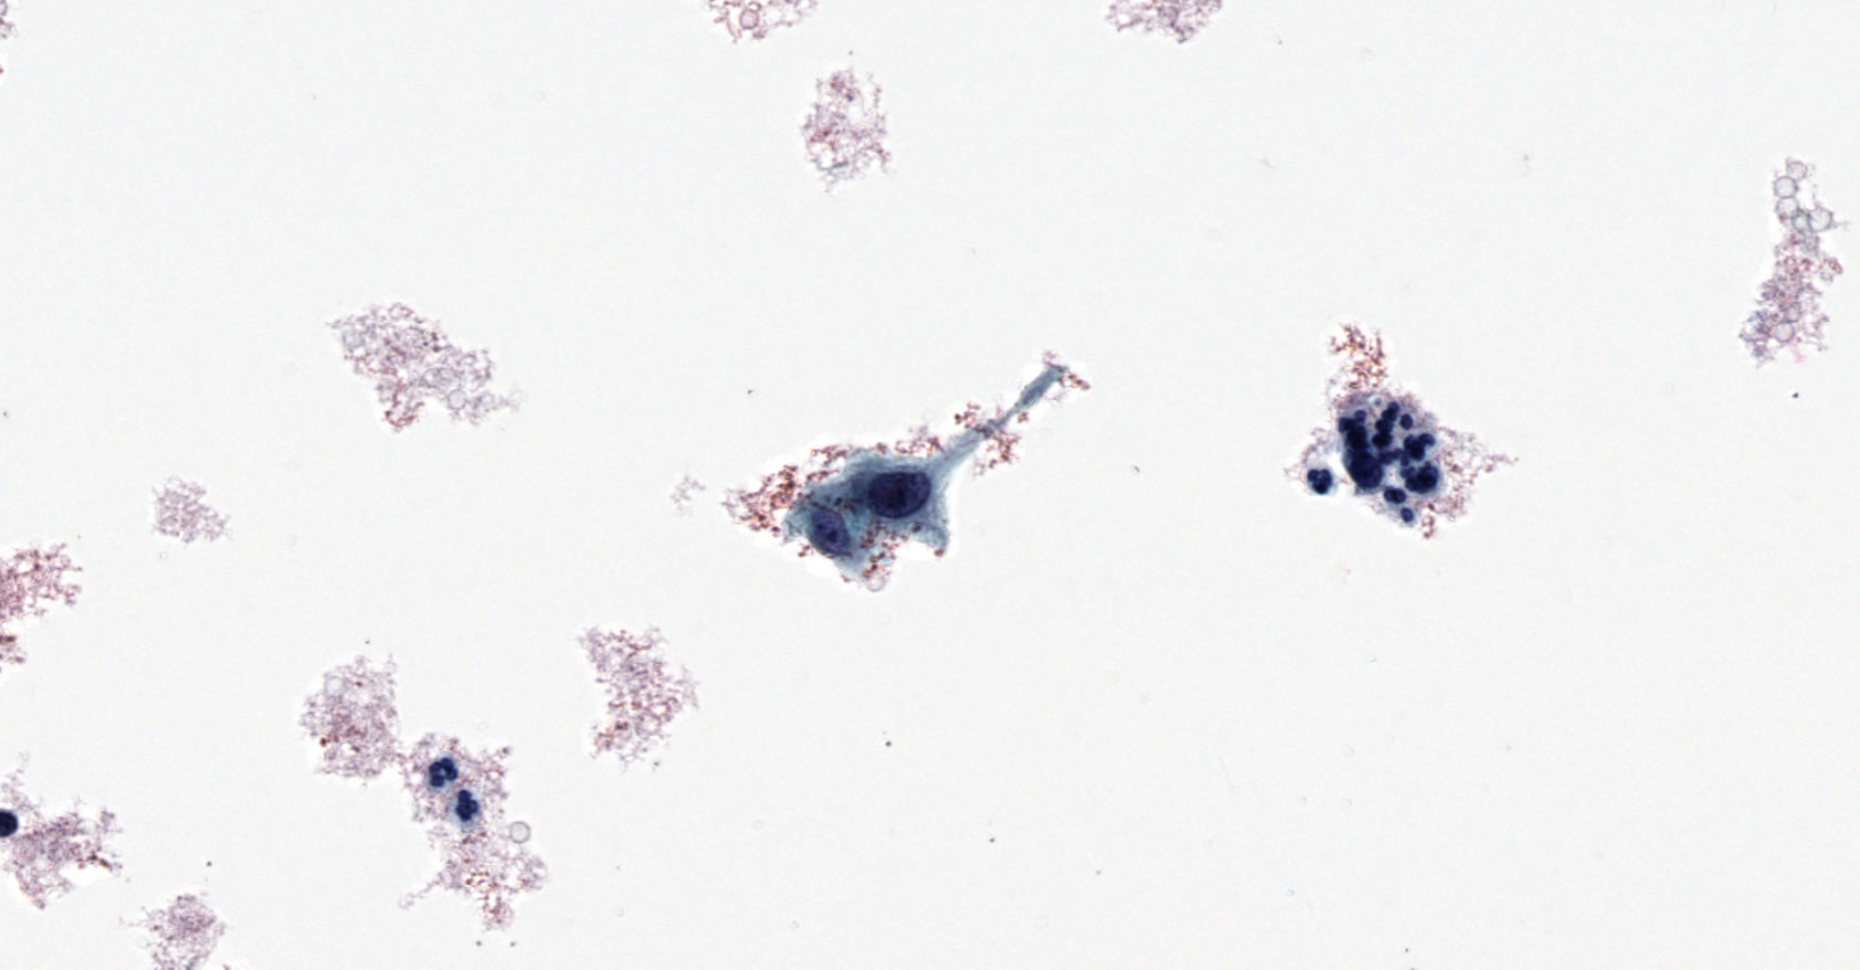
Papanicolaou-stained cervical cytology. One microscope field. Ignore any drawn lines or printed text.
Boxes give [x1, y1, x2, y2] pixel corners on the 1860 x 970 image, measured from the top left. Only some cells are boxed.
1. Polymorphonuclear neutrophil(s): [355, 661, 535, 833]
2. High-grade squamous intraepithelial lesion (HSIL): [744, 357, 1038, 706]
3. Atypical squamous cells, cannot exclude HSIL (ASC-H): [1253, 348, 1561, 604]